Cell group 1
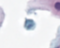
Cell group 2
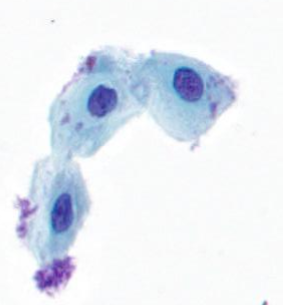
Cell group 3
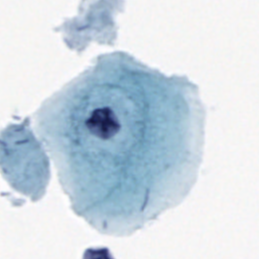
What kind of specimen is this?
Gynecologic cytology (Pap test).
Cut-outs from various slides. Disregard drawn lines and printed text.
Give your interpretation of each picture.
Cell group 1: Trichomonas vaginalis
Cell group 2: parabasal cell(s)
Cell group 3: intermediate squamous cell(s)